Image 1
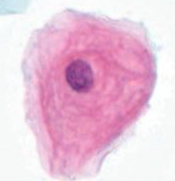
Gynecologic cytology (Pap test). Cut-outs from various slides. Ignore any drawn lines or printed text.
Read as keratotic change.
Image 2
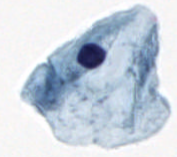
Intermediate squamous cell(s).
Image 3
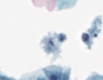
The finding here is Trichomonas vaginalis.
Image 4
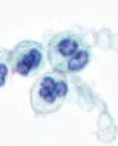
Interpretation: neutrophil(s).